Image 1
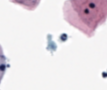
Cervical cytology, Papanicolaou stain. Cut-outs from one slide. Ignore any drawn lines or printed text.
{"finding": "Trichomonas vaginalis", "category": "organism"}
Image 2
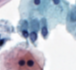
{"finding": "endocervical cell(s)", "category": "normal cellular component"}